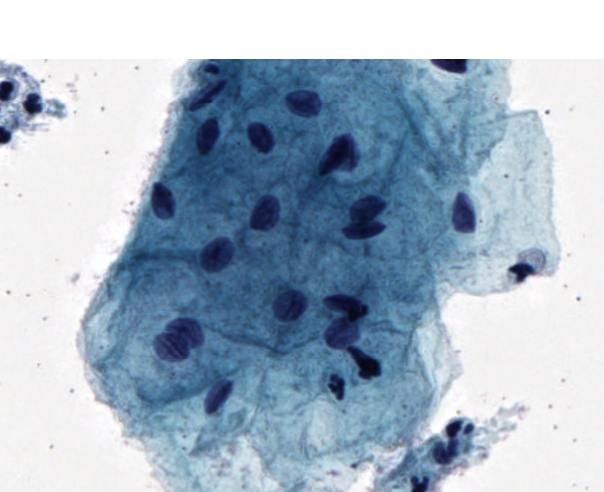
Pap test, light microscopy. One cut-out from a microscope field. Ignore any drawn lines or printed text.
Intermediate squamous cell(s).